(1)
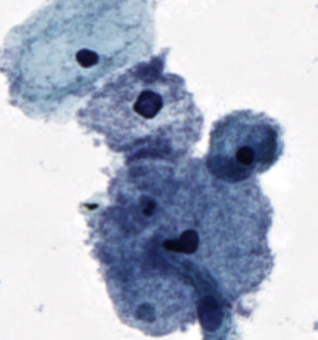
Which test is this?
Cervical Pap test under the microscope.
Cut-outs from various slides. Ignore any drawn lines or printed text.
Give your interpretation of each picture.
Shift in flora suggestive of bacterial vaginosis. Category: organism.
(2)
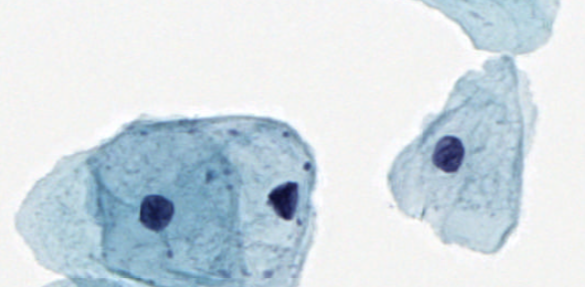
Interpretation: intermediate squamous cell(s).
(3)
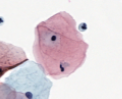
The finding here is superficial squamous cell(s).
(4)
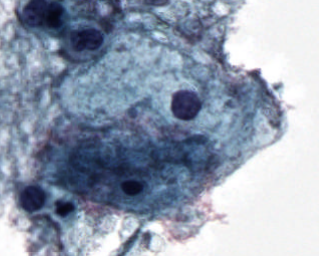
Intermediate squamous cell(s).
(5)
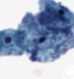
The finding here is shift in flora suggestive of bacterial vaginosis.
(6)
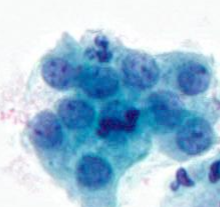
Endocervical cell(s). Category: normal cellular component.
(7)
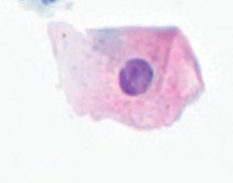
Seen here: keratotic change (category: non-neoplastic finding).
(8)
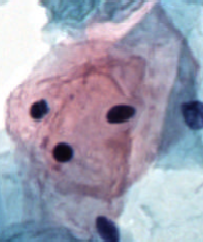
Seen here: superficial squamous cell(s) (category: normal cellular component).